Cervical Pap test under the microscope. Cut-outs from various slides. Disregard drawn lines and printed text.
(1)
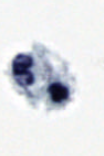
Finding: polymorphonuclear neutrophil(s)
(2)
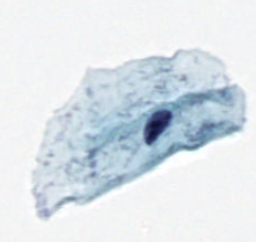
Finding: intermediate squamous cell(s)
Category: normal cellular component
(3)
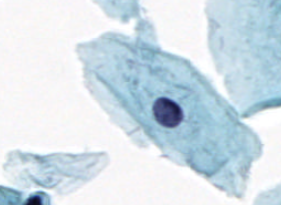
Finding: intermediate squamous cell(s)
Category: normal cellular component
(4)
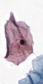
Finding: superficial squamous cell(s)
Category: normal cellular component